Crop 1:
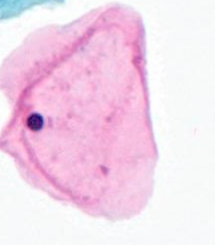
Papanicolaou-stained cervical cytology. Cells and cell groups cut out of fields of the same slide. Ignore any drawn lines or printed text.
Finding: superficial squamous cell(s)
Category: normal cellular component
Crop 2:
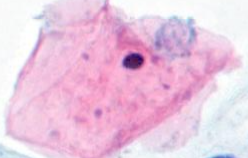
Finding: superficial squamous cell(s)
Category: normal cellular component
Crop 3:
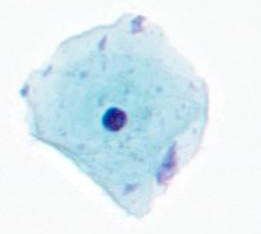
Finding: intermediate squamous cell(s)
Category: normal cellular component